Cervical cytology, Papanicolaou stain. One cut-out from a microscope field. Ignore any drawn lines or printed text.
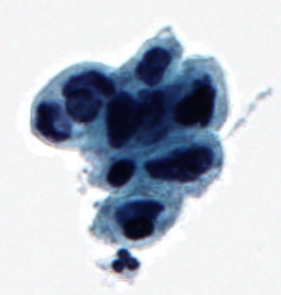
{"finding": "HSIL", "category": "epithelial cell abnormality, squamous"}